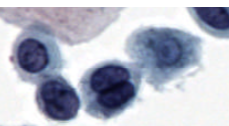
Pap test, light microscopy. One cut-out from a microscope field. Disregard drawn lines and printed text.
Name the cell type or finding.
Read as HSIL.